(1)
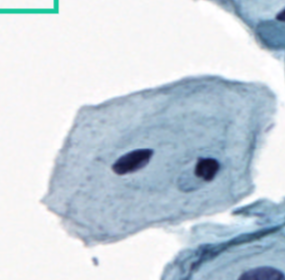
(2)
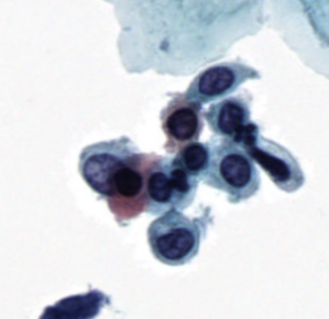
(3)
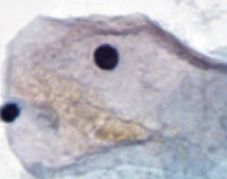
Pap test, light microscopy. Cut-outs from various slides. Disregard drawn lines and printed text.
Image 1: superficial squamous cell(s)
Image 2: high-grade squamous intraepithelial lesion (HSIL)
Image 3: superficial squamous cell(s)